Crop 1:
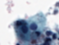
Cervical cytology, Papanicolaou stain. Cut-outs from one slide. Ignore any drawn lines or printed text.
{"finding": "parabasal cell(s)", "category": "normal cellular component"}
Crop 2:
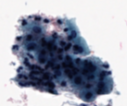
{"finding": "parabasal cell(s)", "category": "normal cellular component"}
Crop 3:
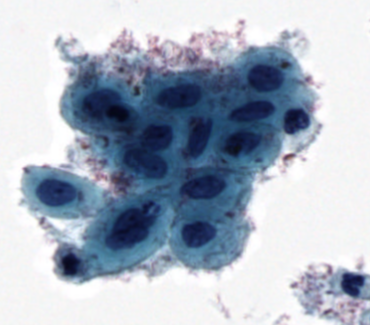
{"finding": "parabasal cell(s)", "category": "normal cellular component"}